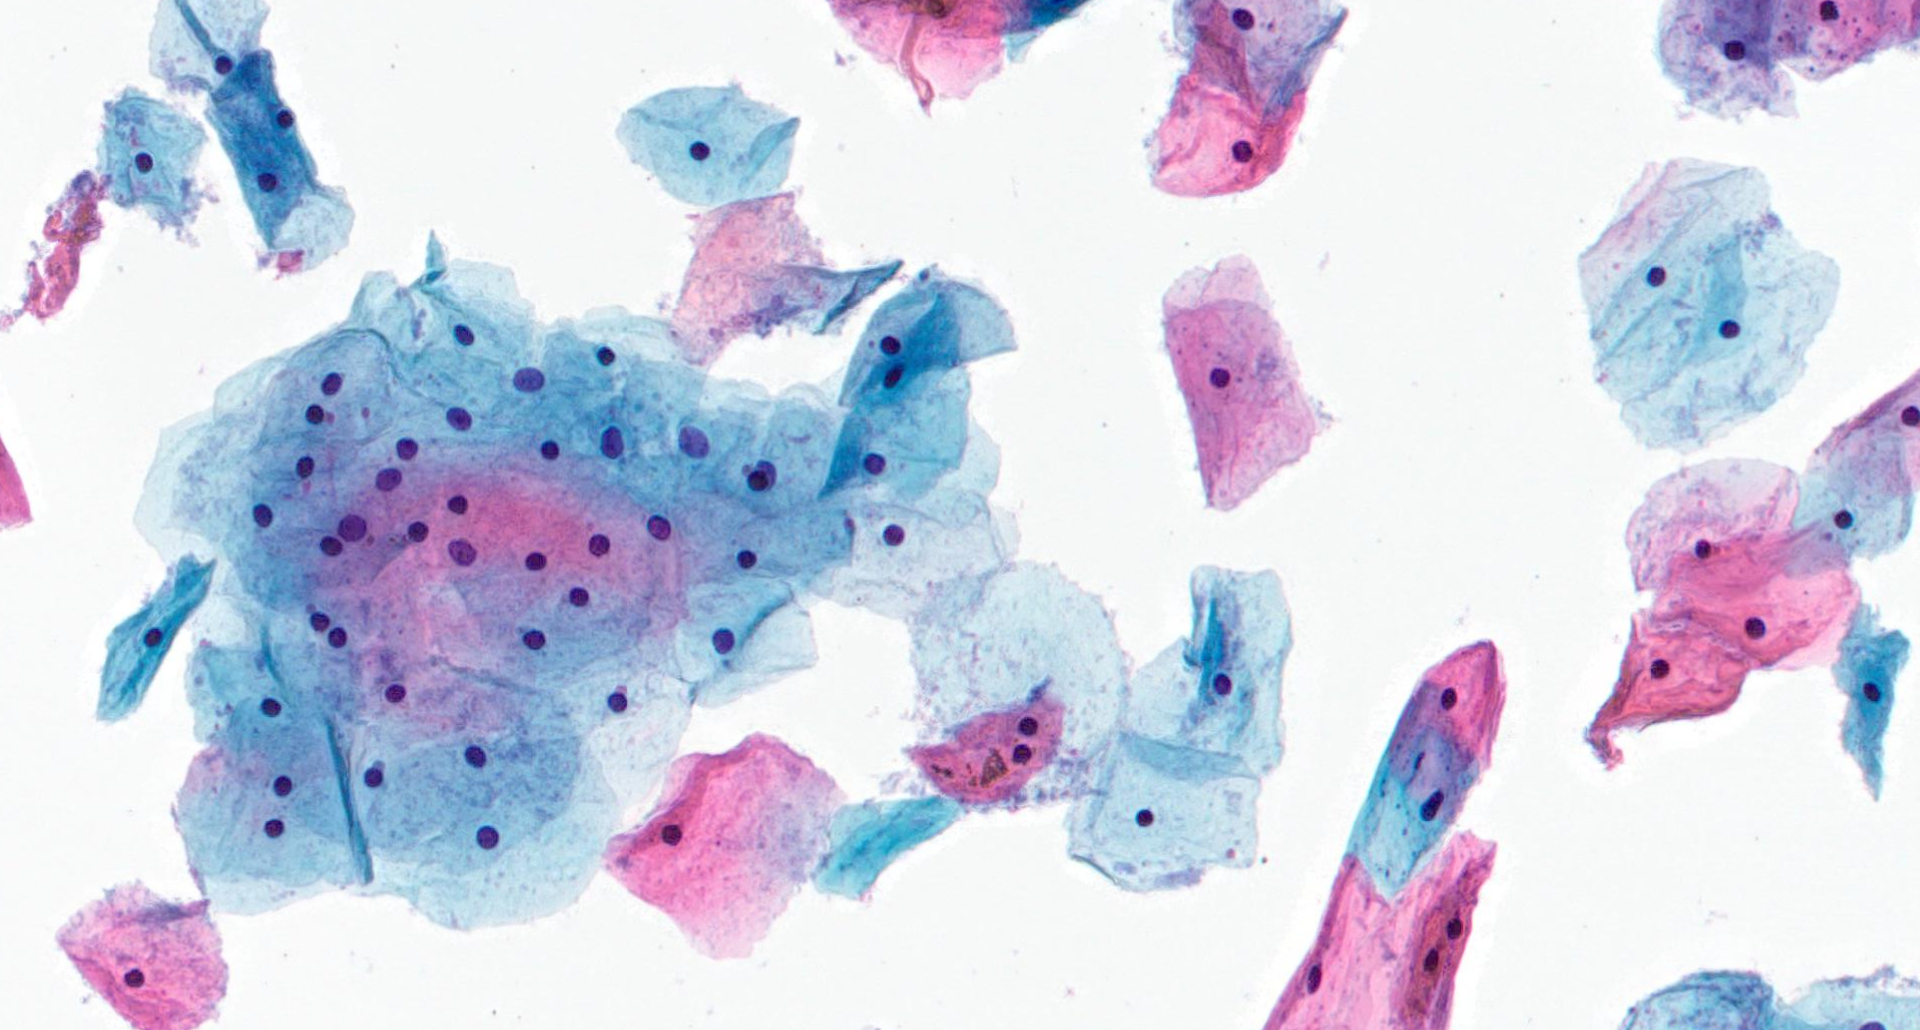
Cervical cytology, Papanicolaou stain.
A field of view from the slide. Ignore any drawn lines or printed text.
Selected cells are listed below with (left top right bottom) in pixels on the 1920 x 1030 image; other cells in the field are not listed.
- (36 854 310 1025): shift in flora suggestive of bacterial vaginosis
- (571 700 873 973): superficial squamous cell(s)
- (612 61 831 223): superficial squamous cell(s)
- (1069 718 1292 902): superficial squamous cell(s)
- (1142 240 1405 567): superficial squamous cell(s)
- (1556 121 1881 476): superficial squamous cell(s)